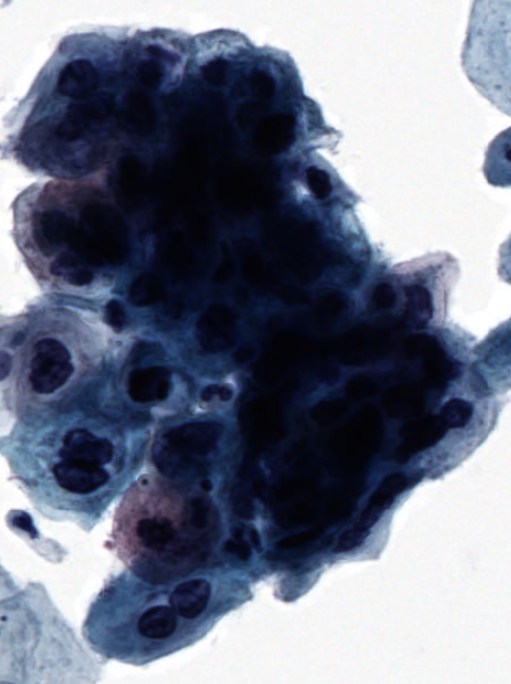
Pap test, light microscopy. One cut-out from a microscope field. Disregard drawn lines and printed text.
Finding: high-grade squamous intraepithelial lesion (HSIL)
Category: epithelial cell abnormality, squamous